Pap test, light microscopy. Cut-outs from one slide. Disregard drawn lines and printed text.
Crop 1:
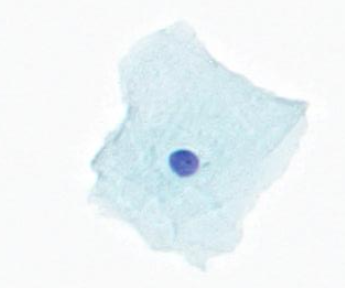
Seen here: intermediate squamous cell(s) (category: normal cellular component).
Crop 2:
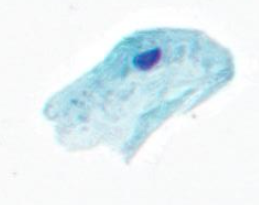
Seen here: intermediate squamous cell(s) (category: normal cellular component).
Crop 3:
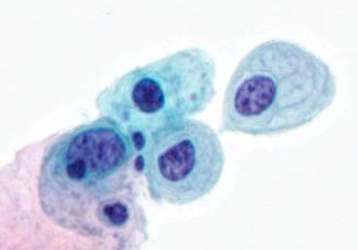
This shows HSIL.
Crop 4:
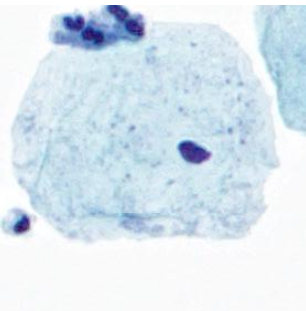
Interpretation: superficial squamous cell(s).
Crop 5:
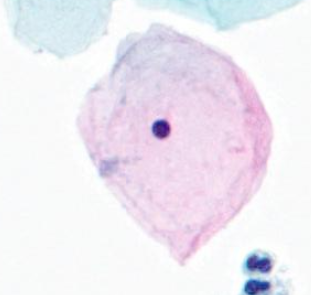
The finding here is superficial squamous cell(s).
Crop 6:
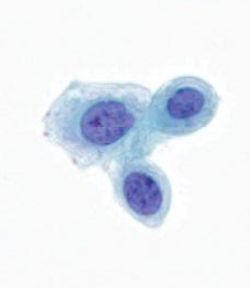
HSIL.
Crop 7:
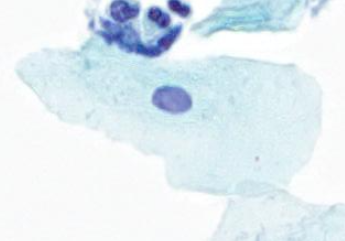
Seen here: atypical squamous cells of undetermined significance (ASC-US) (category: epithelial cell abnormality, squamous).
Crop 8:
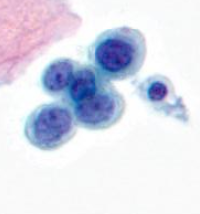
Read as HSIL.